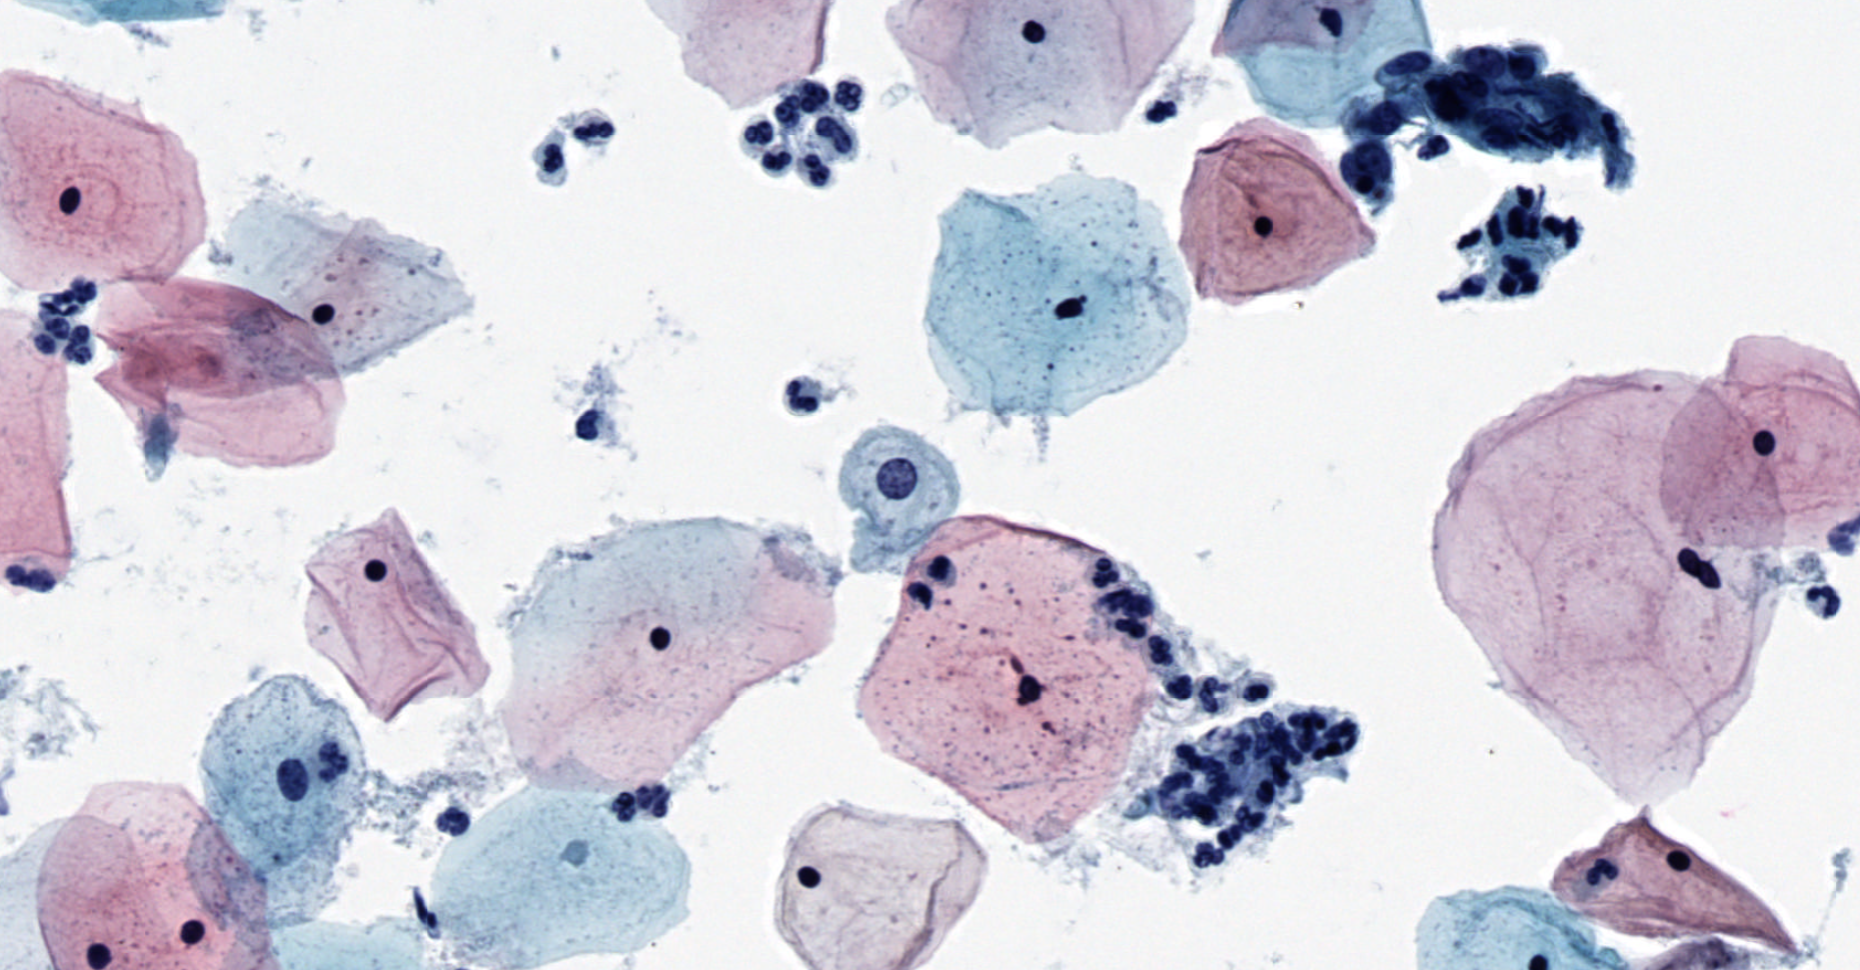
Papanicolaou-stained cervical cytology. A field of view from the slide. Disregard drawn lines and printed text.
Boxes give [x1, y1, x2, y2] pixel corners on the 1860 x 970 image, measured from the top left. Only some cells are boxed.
Superficial squamous cell(s) at [2, 49, 485, 595]
Intermediate squamous cell(s) at [162, 674, 409, 954]
Superficial squamous cell(s) at [269, 460, 861, 792]
Intermediate squamous cell(s) at [411, 735, 725, 970]
Neutrophil(s) at [509, 77, 649, 222]
Neutrophil(s) at [531, 316, 850, 486]
Neutrophil(s) at [725, 45, 922, 213]
Parabasal cell(s) at [811, 375, 988, 587]
Superficial squamous cell(s) at [898, 112, 1388, 410]
Neutrophil(s) at [1060, 539, 1383, 919]
Superficial squamous cell(s) at [1425, 295, 1860, 805]